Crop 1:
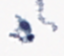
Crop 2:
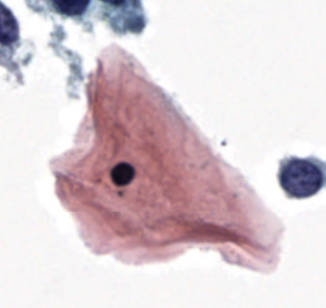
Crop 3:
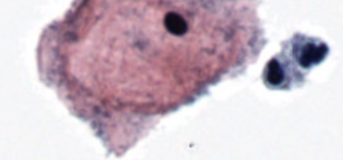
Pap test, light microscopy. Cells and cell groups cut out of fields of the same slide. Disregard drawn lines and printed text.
Crop 1: endocervical glandular cell(s)
Crop 2: superficial squamous cell(s)
Crop 3: Gardnerella vaginalis (shift in flora suggestive of bacterial vaginosis)